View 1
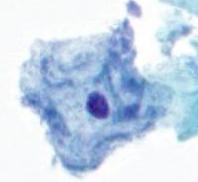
Papanicolaou-stained cervical cytology.
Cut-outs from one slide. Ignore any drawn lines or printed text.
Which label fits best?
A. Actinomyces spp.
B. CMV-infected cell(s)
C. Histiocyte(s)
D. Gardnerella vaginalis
D. Gardnerella vaginalis
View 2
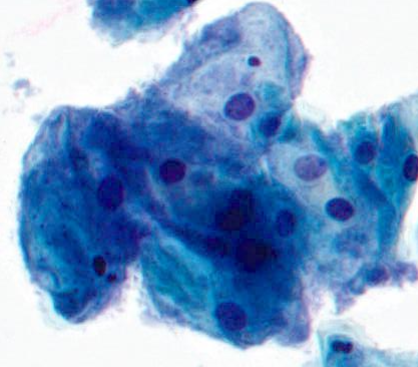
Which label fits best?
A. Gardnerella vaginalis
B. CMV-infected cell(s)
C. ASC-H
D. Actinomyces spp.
A. Gardnerella vaginalis